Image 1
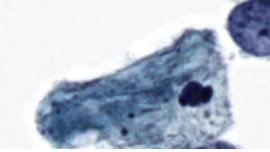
Papanicolaou-stained cervical cytology.
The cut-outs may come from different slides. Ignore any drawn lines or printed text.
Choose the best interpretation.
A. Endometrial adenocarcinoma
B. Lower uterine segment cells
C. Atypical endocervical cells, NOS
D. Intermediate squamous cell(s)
D. Intermediate squamous cell(s)
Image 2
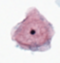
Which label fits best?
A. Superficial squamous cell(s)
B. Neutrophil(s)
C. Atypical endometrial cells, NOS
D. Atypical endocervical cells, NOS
A. Superficial squamous cell(s)
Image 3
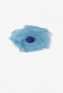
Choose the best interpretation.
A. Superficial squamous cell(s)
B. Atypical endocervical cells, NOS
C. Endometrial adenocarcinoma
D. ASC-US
A. Superficial squamous cell(s)